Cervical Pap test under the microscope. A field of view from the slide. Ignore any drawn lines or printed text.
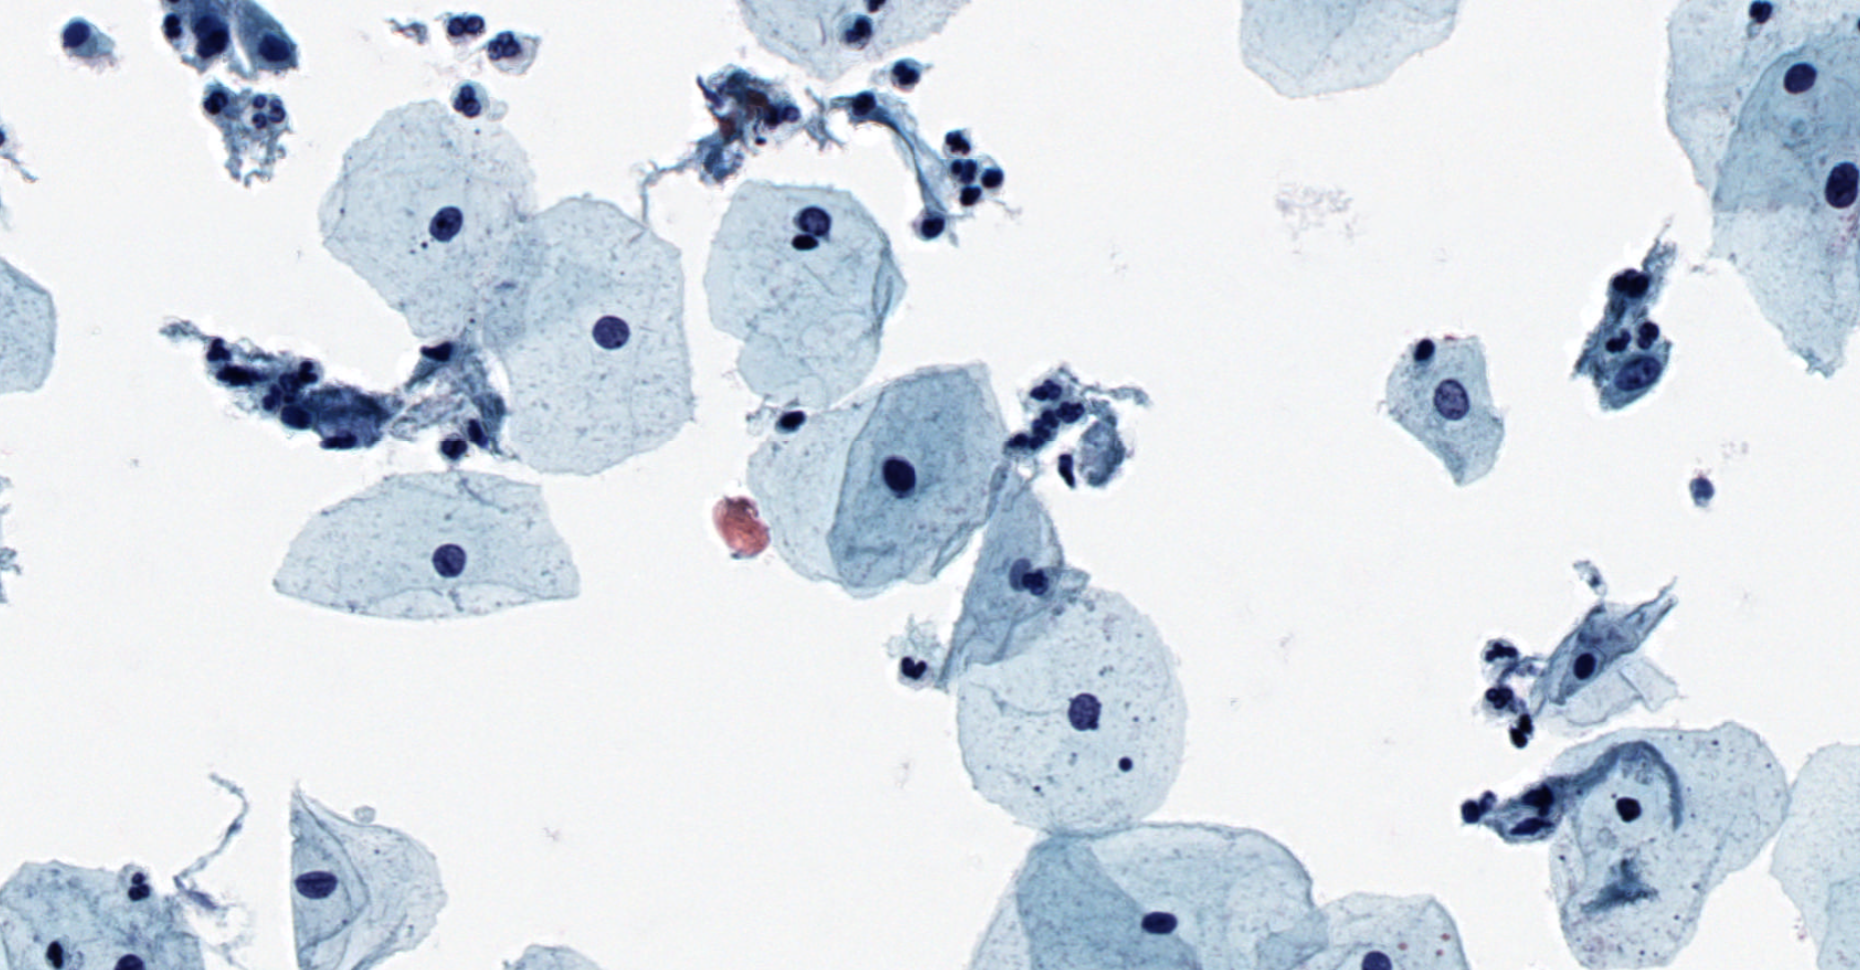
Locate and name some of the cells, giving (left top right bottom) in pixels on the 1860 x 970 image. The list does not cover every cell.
- (264 101 1272 816): intermediate squamous cell(s)
- (1361 300 1536 517): intermediate squamous cell(s)
- (1482 619 1860 958): superficial squamous cell(s)
- (1650 0 1860 418): intermediate squamous cell(s)